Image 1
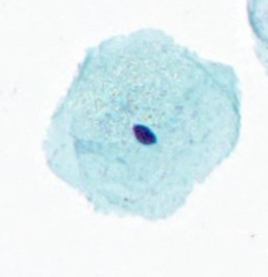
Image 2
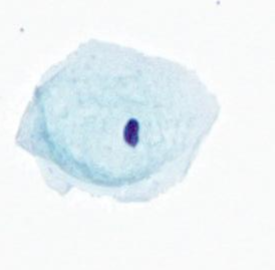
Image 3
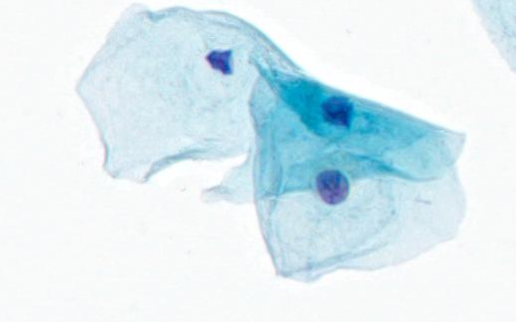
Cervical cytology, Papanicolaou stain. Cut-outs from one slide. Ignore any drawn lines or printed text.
Image 1: superficial squamous cell(s)
Image 2: superficial squamous cell(s)
Image 3: intermediate squamous cell(s)